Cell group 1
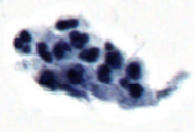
Cervical Pap test under the microscope.
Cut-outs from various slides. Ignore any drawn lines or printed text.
This shows neutrophil(s).
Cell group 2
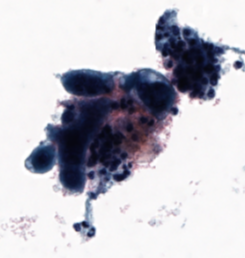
Cellular changes consistent with herpes simplex virus.
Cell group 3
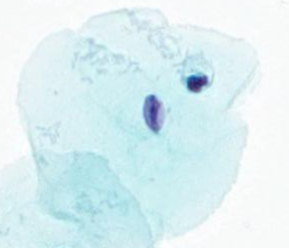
Seen here: intermediate squamous cell(s) (category: normal cellular component).
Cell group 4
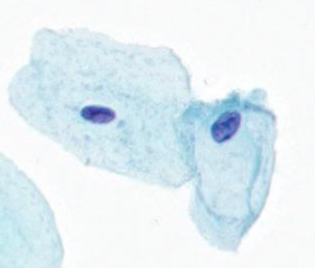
The finding here is intermediate squamous cell(s).
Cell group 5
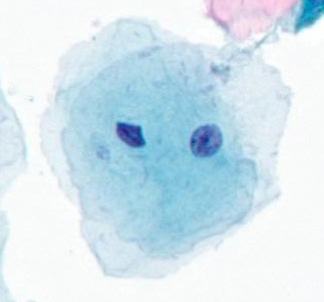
Read as intermediate squamous cell(s).
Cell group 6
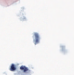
Seen here: Trichomonas vaginalis (category: organism).
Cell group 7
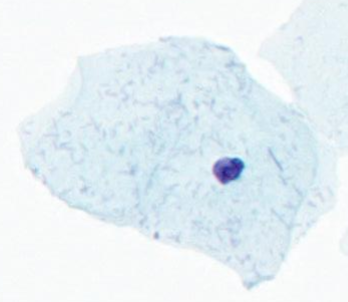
This shows superficial squamous cell(s).
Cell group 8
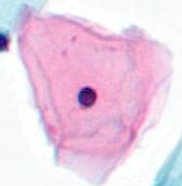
Seen here: superficial squamous cell(s) (category: normal cellular component).